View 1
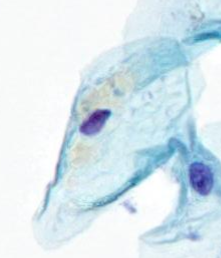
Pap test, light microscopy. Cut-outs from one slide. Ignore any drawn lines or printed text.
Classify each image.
The finding here is low-grade squamous intraepithelial lesion (LSIL).
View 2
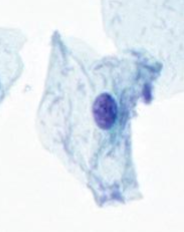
Interpretation: atypical squamous cells of undetermined significance (ASC-US).
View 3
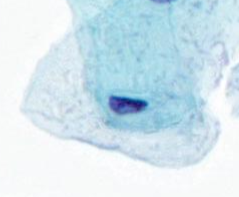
This shows atypical squamous cells of undetermined significance (ASC-US).